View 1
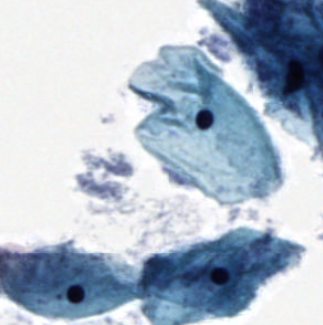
Papanicolaou-stained cervical cytology.
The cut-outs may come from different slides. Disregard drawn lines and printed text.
Superficial squamous cell(s).
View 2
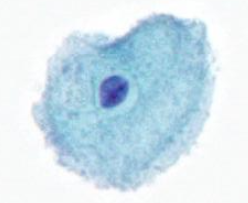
Intermediate squamous cell(s).
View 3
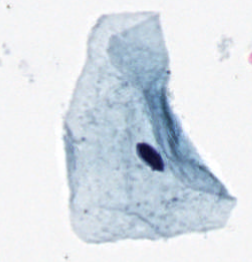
The finding here is superficial squamous cell(s).